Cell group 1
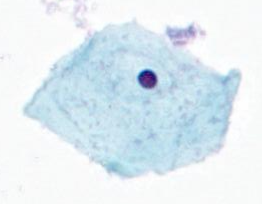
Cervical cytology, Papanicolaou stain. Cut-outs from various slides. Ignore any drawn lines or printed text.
{"finding": "superficial squamous cell(s)", "category": "normal cellular component"}
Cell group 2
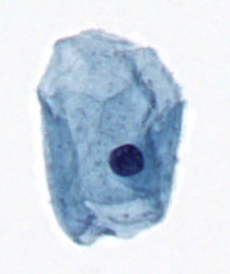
{"finding": "intermediate squamous cell(s)", "category": "normal cellular component"}
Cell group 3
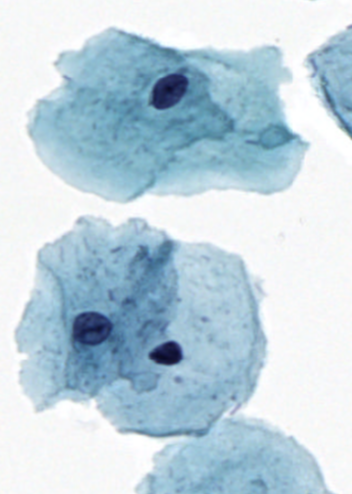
{"finding": "intermediate squamous cell(s)", "category": "normal cellular component"}
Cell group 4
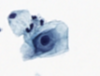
{"finding": "ASC-US", "category": "epithelial cell abnormality, squamous"}
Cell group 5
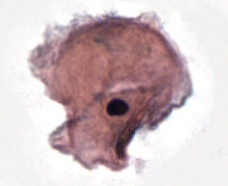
{"finding": "superficial squamous cell(s)", "category": "normal cellular component"}
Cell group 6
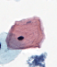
{"finding": "superficial squamous cell(s)", "category": "normal cellular component"}